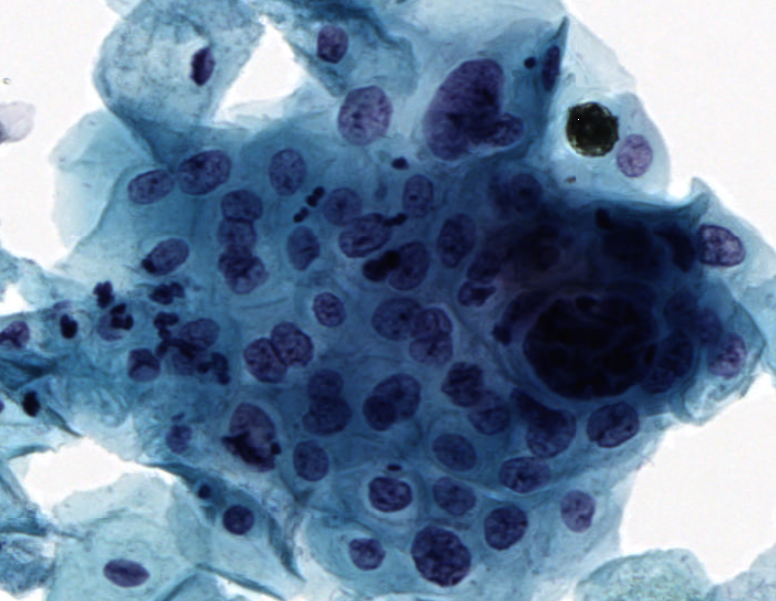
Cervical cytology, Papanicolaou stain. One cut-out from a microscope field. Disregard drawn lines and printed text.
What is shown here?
The finding here is atypical squamous cells, cannot exclude HSIL (ASC-H).